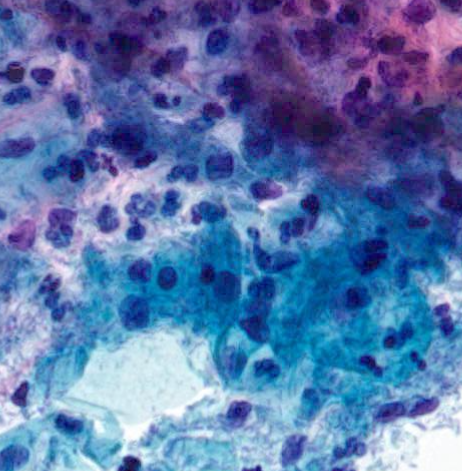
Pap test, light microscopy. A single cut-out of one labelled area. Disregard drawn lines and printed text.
Finding: intermediate squamous cell(s)
Category: normal cellular component